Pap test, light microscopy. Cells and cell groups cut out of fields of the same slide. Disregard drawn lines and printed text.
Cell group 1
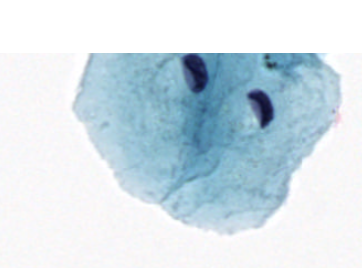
This shows intermediate squamous cell(s).
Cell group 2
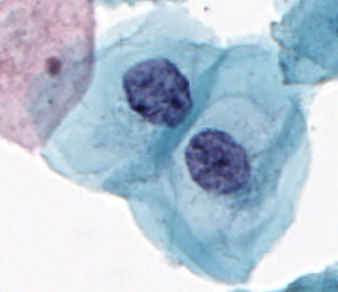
This shows LSIL.
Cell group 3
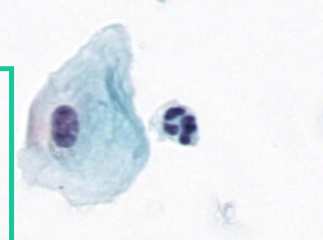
Interpretation: intermediate squamous cell(s).
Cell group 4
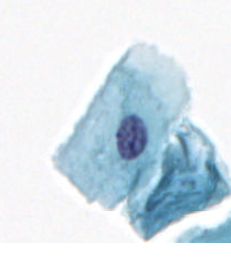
The finding here is intermediate squamous cell(s).
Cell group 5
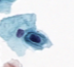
Read as ASC-US.